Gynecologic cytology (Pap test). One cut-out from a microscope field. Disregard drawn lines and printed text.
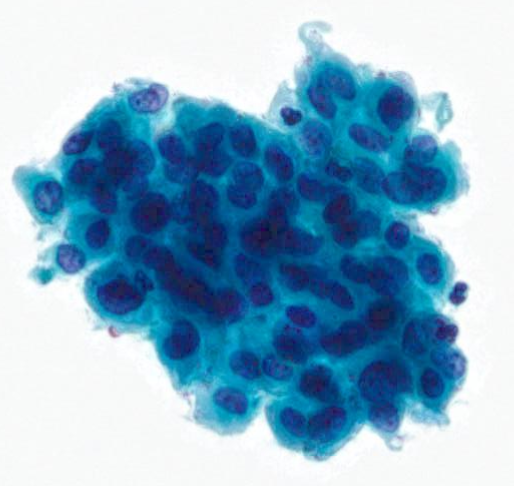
Squamous metaplasia.